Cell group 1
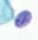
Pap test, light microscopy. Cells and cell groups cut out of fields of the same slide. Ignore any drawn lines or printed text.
Finding: lymphocyte(s)
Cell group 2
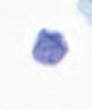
Finding: lymphocyte(s)
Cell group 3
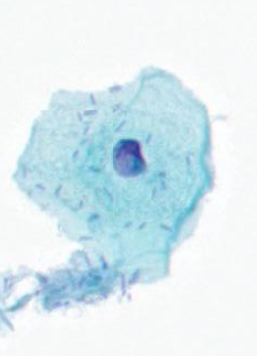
Finding: intermediate squamous cell(s)
Category: normal cellular component
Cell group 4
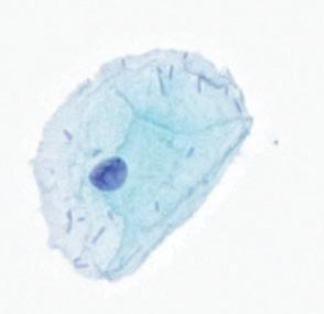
Finding: intermediate squamous cell(s)
Category: normal cellular component
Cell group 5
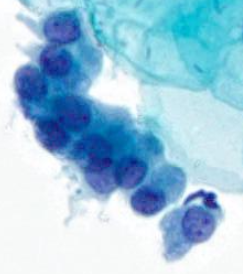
Finding: endocervical cell(s)
Category: normal cellular component
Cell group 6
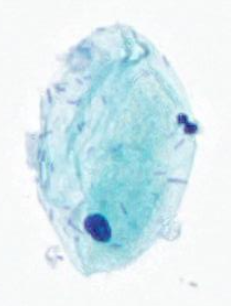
Finding: intermediate squamous cell(s)
Category: normal cellular component